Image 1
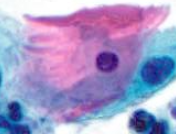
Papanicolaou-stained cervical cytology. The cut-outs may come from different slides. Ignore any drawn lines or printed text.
Superficial squamous cell(s).
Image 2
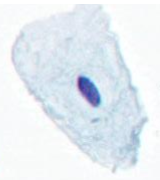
This shows intermediate squamous cell(s).
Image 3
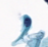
Squamous metaplasia.
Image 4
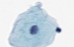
Intermediate squamous cell(s). Category: normal cellular component.
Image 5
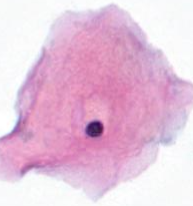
This shows superficial squamous cell(s).